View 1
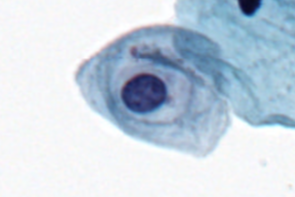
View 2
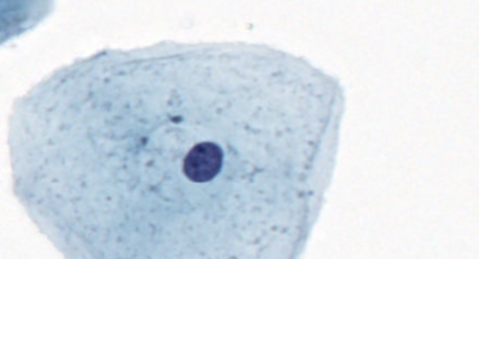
Pap test, light microscopy.
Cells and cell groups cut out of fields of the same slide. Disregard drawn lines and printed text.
{"view_1": "LSIL", "view_2": "intermediate squamous cell(s)"}